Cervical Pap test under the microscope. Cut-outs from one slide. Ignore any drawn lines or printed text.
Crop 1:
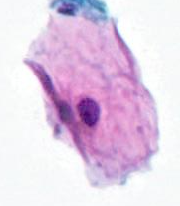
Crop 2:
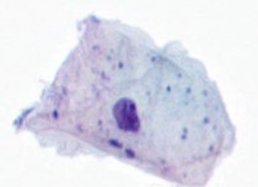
Crop 1: superficial squamous cell(s)
Crop 2: intermediate squamous cell(s)